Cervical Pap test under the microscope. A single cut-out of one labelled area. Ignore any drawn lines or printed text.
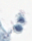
Seen here: Trichomonas vaginalis (category: organism).